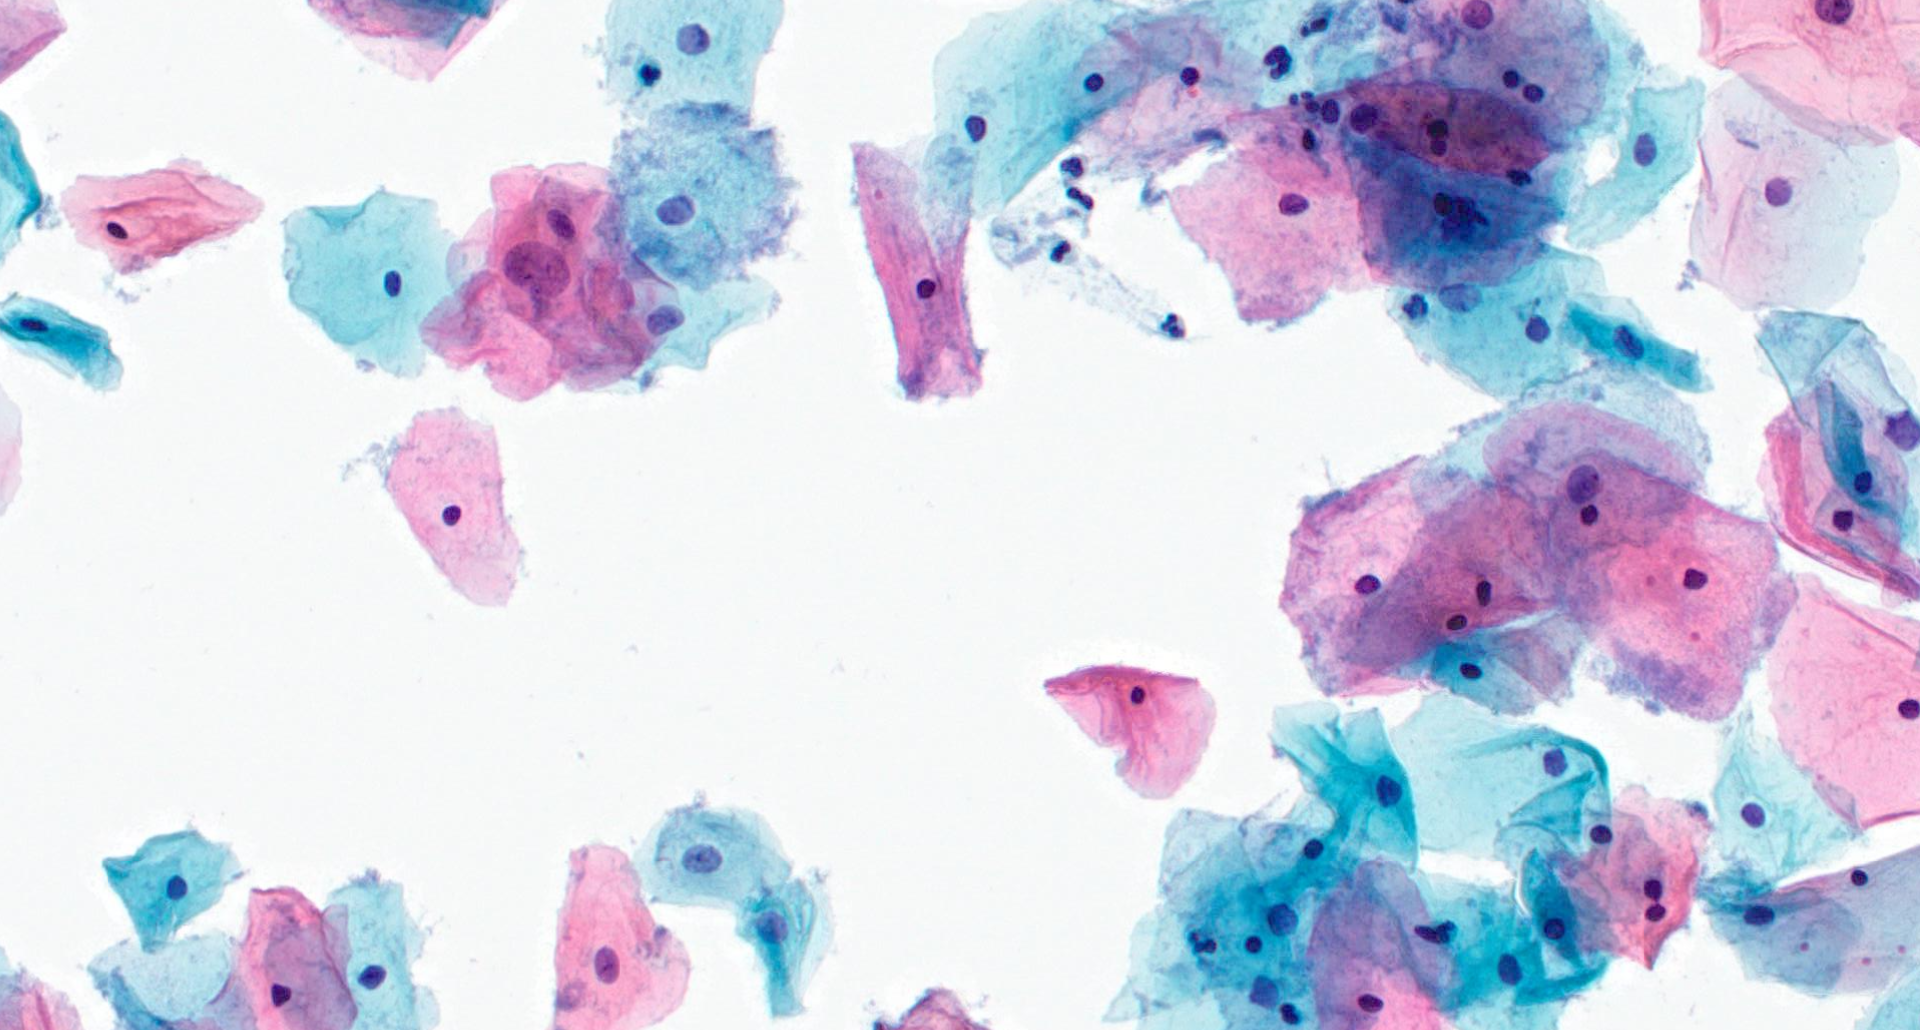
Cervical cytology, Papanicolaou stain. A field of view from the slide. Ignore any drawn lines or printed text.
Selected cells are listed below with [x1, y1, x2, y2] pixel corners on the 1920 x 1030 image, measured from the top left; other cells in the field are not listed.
1. Superficial squamous cell(s): [29, 130, 282, 327]
2. Superficial squamous cell(s): [343, 401, 568, 649]
3. ASC-US: [404, 119, 686, 401]
4. Superficial squamous cell(s): [819, 0, 1164, 439]
5. Superficial squamous cell(s): [1031, 618, 1234, 839]
6. Superficial squamous cell(s): [1245, 403, 1796, 744]